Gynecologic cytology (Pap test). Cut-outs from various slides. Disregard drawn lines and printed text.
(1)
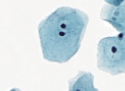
Seen here: superficial squamous cell(s) (category: normal cellular component).
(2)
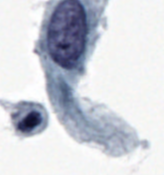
This shows endocervical glandular cell(s).
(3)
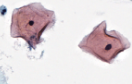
Interpretation: superficial squamous cell(s).
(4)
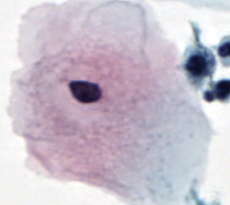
Seen here: superficial squamous cell(s) (category: normal cellular component).
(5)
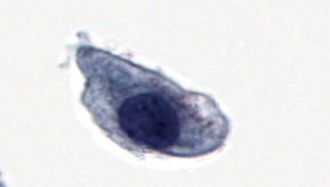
Atypical squamous cells of undetermined significance (ASC-US).
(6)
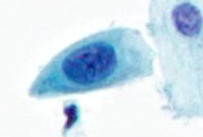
ASC-H.